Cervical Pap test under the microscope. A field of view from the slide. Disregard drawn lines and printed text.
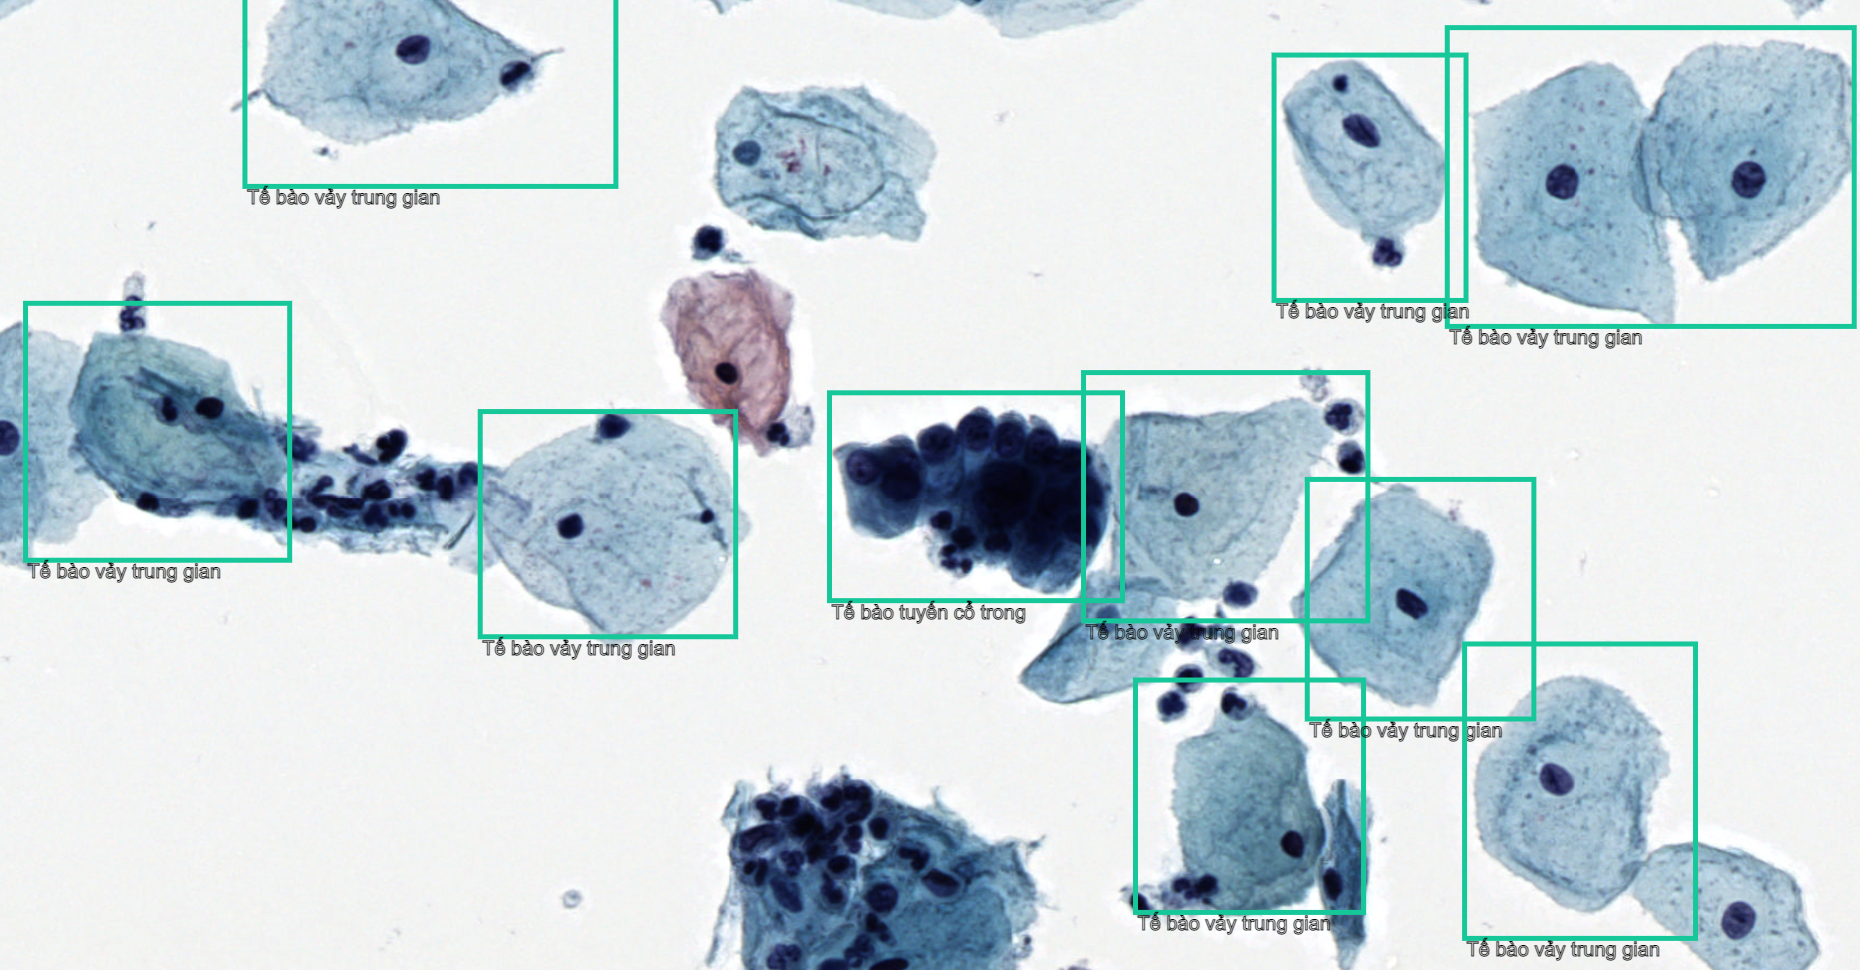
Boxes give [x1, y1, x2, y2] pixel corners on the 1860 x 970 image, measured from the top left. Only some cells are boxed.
1. Intermediate squamous cell(s): [26, 303, 290, 560]
2. Intermediate squamous cell(s): [245, 0, 616, 186]
3. Neutrophil(s): [290, 381, 466, 617]
4. Intermediate squamous cell(s): [480, 412, 736, 637]
5. Endocervical glandular cell(s): [830, 393, 1123, 601]
6. Intermediate squamous cell(s): [1084, 373, 1368, 621]
7. Intermediate squamous cell(s): [1136, 680, 1364, 912]
8. Intermediate squamous cell(s): [1274, 55, 1466, 300]
9. Intermediate squamous cell(s): [1307, 479, 1534, 719]
10. Intermediate squamous cell(s): [1447, 28, 1854, 326]
11. Intermediate squamous cell(s): [1465, 644, 1696, 938]